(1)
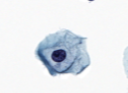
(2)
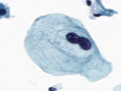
Cervical cytology, Papanicolaou stain.
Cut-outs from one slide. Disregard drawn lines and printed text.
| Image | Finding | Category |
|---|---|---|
| 1 | low-grade squamous intraepithelial lesion (LSIL) | epithelial cell abnormality, squamous |
| 2 | atypical squamous cells of undetermined significance (ASC-US) | epithelial cell abnormality, squamous |